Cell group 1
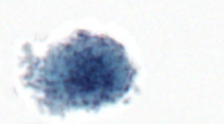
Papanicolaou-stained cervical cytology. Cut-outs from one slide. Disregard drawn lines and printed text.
{"finding": "Gardnerella vaginalis", "category": "organism"}
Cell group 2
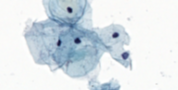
{"finding": "superficial squamous cell(s)", "category": "normal cellular component"}
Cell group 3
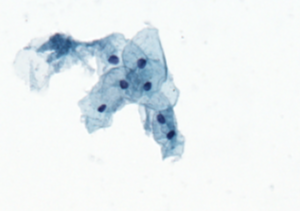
{"finding": "intermediate squamous cell(s)", "category": "normal cellular component"}
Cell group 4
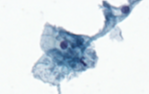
{"finding": "Gardnerella vaginalis", "category": "organism"}
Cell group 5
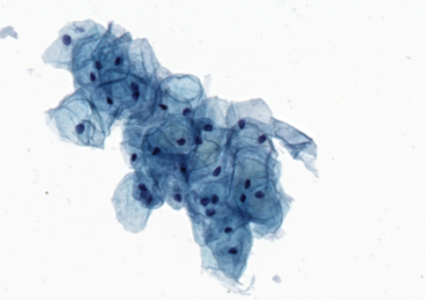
{"finding": "intermediate squamous cell(s)", "category": "normal cellular component"}